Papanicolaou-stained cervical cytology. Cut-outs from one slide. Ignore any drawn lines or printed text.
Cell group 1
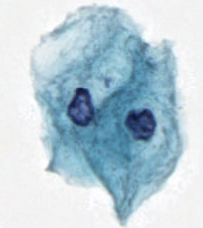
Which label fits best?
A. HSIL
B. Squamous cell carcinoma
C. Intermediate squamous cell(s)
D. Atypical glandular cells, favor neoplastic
C. Intermediate squamous cell(s)
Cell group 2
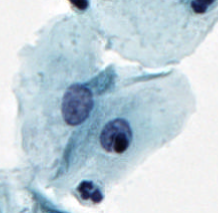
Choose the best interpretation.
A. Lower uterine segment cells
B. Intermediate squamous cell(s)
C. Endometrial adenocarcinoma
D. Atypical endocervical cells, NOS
B. Intermediate squamous cell(s)